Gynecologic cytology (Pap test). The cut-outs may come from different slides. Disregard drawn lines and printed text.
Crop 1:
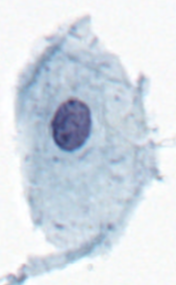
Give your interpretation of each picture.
This shows intermediate squamous cell(s).
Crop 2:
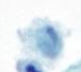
Trichomonas vaginalis.
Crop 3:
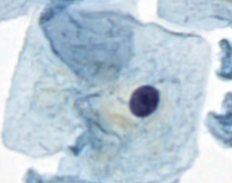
Intermediate squamous cell(s). Category: normal cellular component.
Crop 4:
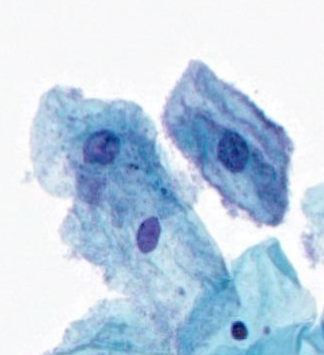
Read as Gardnerella vaginalis.
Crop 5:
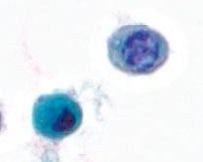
The finding here is high-grade squamous intraepithelial lesion (HSIL).